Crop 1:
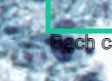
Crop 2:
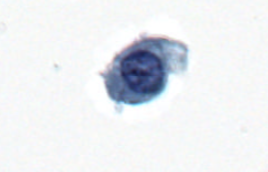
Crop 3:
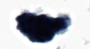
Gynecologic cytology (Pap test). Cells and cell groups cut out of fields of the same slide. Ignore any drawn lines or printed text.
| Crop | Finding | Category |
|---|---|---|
| 1 | neutrophil(s) | - |
| 2 | atypical glandular cells, NOS | epithelial cell abnormality, glandular |
| 3 | atypical glandular cells, favor neoplastic (AGC-FN) | epithelial cell abnormality, glandular |